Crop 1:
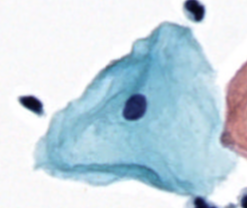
Pap test, light microscopy.
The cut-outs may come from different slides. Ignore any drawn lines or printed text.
This shows intermediate squamous cell(s).
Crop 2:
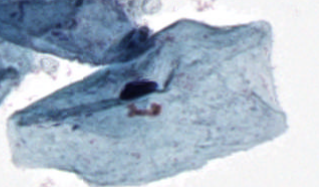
The finding here is intermediate squamous cell(s).
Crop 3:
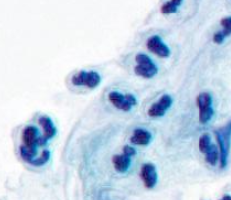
Interpretation: neutrophil(s).
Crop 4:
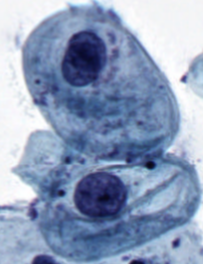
Interpretation: ASC-US.
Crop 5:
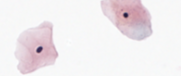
This shows superficial squamous cell(s).
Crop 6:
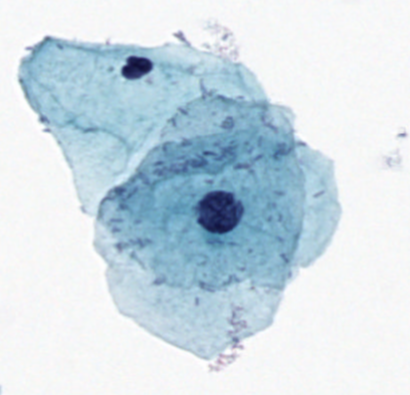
Seen here: intermediate squamous cell(s) (category: normal cellular component).
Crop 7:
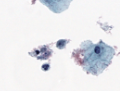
This shows Trichomonas vaginalis.
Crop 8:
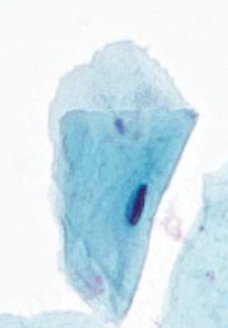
Seen here: superficial squamous cell(s) (category: normal cellular component).